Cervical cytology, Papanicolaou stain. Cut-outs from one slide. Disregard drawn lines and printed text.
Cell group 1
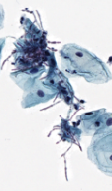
The finding here is fungal organisms morphologically consistent with Candida spp.
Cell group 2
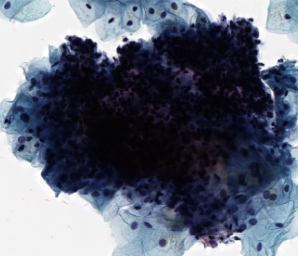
The finding here is polymorphonuclear neutrophil(s).
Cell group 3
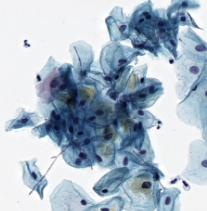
The finding here is fungal organisms morphologically consistent with Candida spp.
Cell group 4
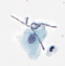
Seen here: fungal organisms morphologically consistent with Candida spp. (category: organism).
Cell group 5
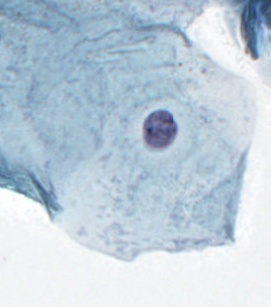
Seen here: intermediate squamous cell(s) (category: normal cellular component).
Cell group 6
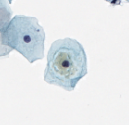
Read as superficial squamous cell(s).